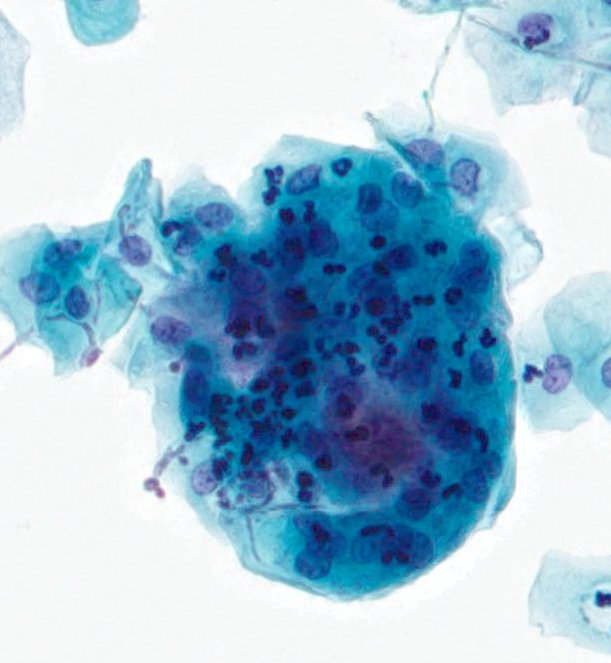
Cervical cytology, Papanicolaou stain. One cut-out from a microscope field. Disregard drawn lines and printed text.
This shows Candida spp.